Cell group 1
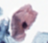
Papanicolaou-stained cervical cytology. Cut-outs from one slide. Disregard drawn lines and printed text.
Superficial squamous cell(s).
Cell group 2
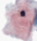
Read as superficial squamous cell(s).
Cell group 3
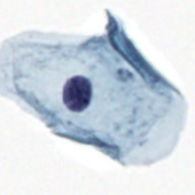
Intermediate squamous cell(s). Category: normal cellular component.
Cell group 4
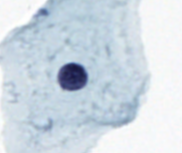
This shows intermediate squamous cell(s).
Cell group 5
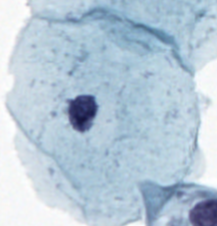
The finding here is intermediate squamous cell(s).